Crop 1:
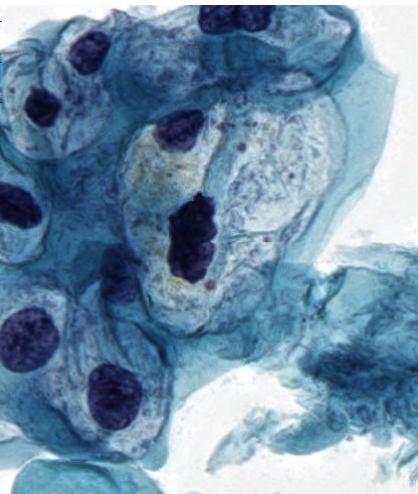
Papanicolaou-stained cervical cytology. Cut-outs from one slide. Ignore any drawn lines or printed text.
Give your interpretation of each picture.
Interpretation: LSIL.
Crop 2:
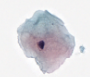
Superficial squamous cell(s).